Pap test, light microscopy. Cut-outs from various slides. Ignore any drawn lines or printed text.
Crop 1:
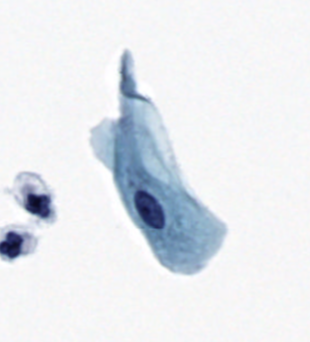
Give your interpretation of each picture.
Seen here: intermediate squamous cell(s) (category: normal cellular component).
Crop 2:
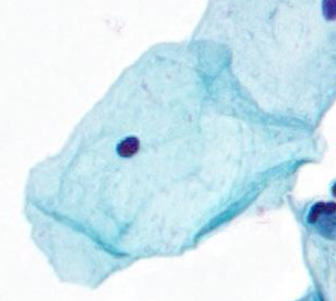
Superficial squamous cell(s). Category: normal cellular component.
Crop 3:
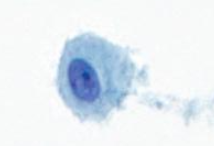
Parabasal cell(s). Category: normal cellular component.
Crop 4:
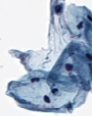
This shows intermediate squamous cell(s).